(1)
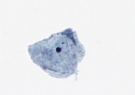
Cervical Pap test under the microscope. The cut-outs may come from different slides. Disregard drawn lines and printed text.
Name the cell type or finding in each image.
Gardnerella vaginalis (shift in flora suggestive of bacterial vaginosis). Category: organism.
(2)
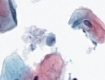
The finding here is Trichomonas vaginalis.
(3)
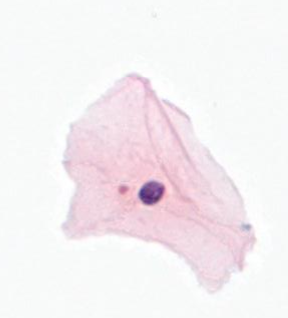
This shows superficial squamous cell(s).
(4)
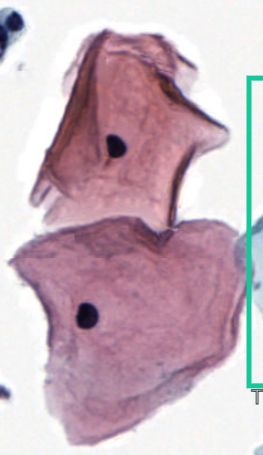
Interpretation: superficial squamous cell(s).
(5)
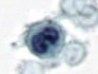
The finding here is polymorphonuclear neutrophil(s).